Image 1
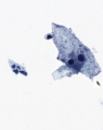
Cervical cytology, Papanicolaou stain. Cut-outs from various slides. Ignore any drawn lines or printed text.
Interpretation: Gardnerella vaginalis.
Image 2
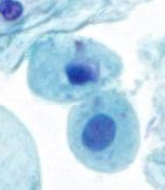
Squamous metaplasia. Category: non-neoplastic finding.
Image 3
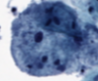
Read as Gardnerella vaginalis.
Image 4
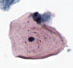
This shows superficial squamous cell(s).
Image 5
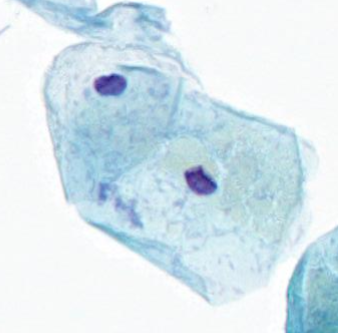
ASC-US.
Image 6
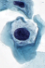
Seen here: low-grade squamous intraepithelial lesion (LSIL) (category: epithelial cell abnormality, squamous).
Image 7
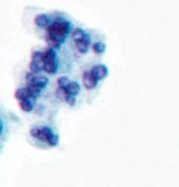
Neutrophil(s).
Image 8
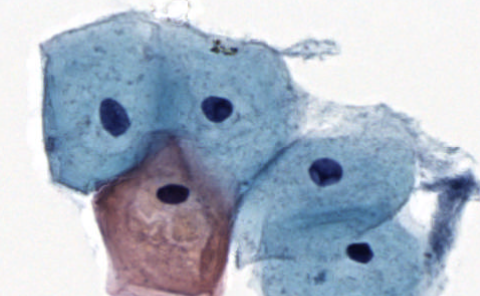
Superficial squamous cell(s).